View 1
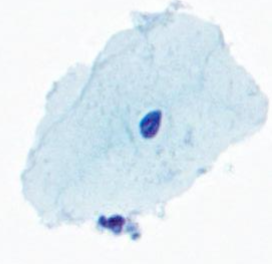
Gynecologic cytology (Pap test).
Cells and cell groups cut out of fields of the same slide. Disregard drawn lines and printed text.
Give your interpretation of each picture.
The finding here is superficial squamous cell(s).
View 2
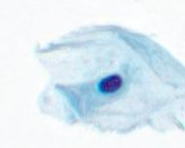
Interpretation: superficial squamous cell(s).
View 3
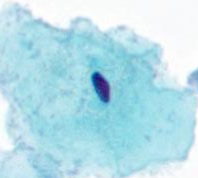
Superficial squamous cell(s).
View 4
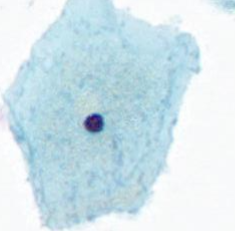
This shows superficial squamous cell(s).